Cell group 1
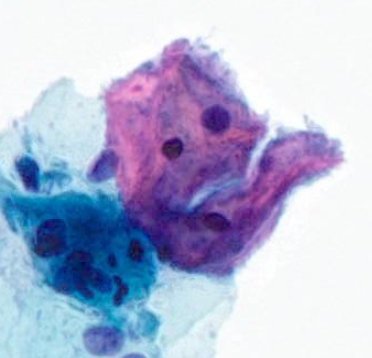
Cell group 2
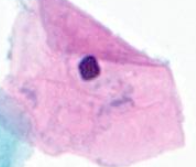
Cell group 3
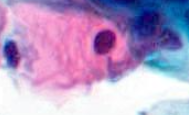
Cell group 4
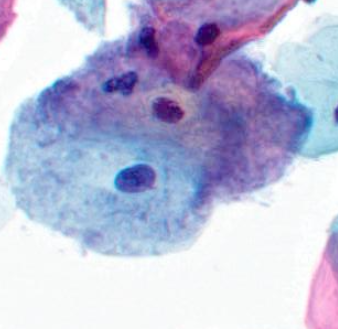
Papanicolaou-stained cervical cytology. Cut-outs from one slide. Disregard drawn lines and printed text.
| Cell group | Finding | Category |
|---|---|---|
| 1 | shift in flora suggestive of bacterial vaginosis | organism |
| 2 | superficial squamous cell(s) | normal cellular component |
| 3 | superficial squamous cell(s) | normal cellular component |
| 4 | shift in flora suggestive of bacterial vaginosis | organism |